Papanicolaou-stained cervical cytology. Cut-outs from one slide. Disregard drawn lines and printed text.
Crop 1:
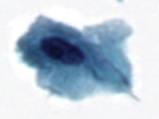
Low-grade squamous intraepithelial lesion (LSIL).
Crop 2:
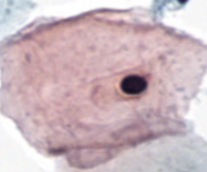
The finding here is superficial squamous cell(s).
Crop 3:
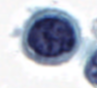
Read as atypical squamous cells, cannot exclude HSIL (ASC-H).
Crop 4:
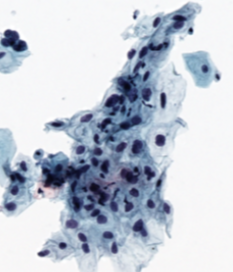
This shows atypical squamous cells of undetermined significance (ASC-US).
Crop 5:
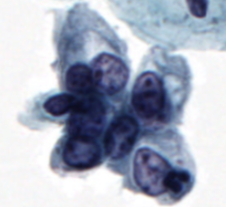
High-grade squamous intraepithelial lesion (HSIL).
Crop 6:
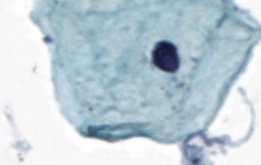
This shows superficial squamous cell(s).